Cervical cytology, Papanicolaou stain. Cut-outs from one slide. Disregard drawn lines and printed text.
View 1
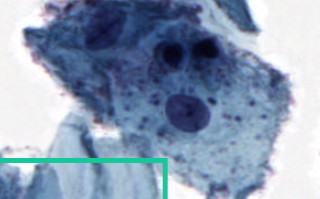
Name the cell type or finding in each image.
Read as intermediate squamous cell(s).
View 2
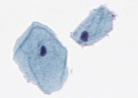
Interpretation: intermediate squamous cell(s).